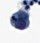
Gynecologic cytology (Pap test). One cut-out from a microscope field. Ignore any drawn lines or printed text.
HSIL.